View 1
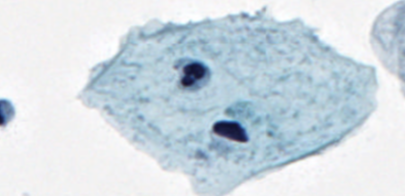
Pap test, light microscopy.
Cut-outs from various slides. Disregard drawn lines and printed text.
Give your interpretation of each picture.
Superficial squamous cell(s). Category: normal cellular component.
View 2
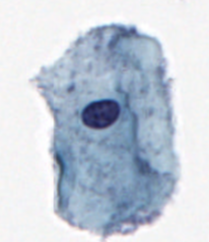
This shows intermediate squamous cell(s).
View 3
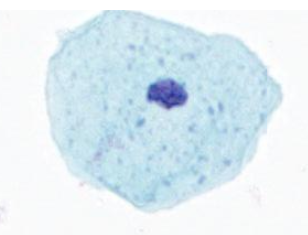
Seen here: intermediate squamous cell(s) (category: normal cellular component).
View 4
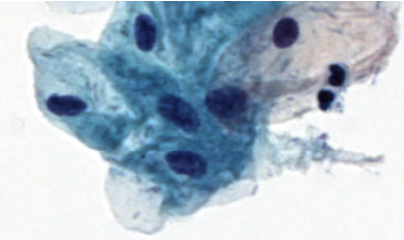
The finding here is ASC-US.
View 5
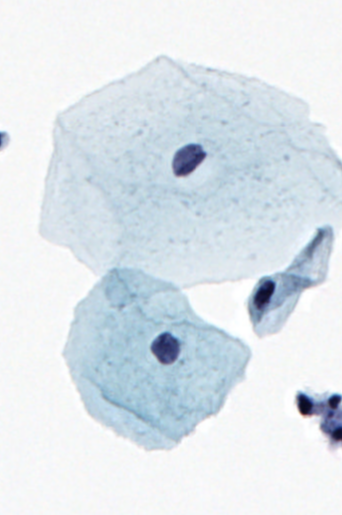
The finding here is intermediate squamous cell(s).
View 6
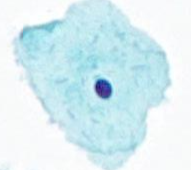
The finding here is superficial squamous cell(s).